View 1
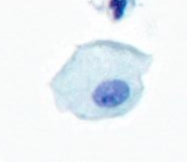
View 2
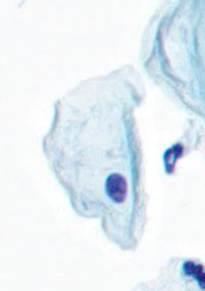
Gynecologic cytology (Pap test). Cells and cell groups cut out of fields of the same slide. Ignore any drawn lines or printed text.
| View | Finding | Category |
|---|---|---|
| 1 | ASC-US | epithelial cell abnormality, squamous |
| 2 | intermediate squamous cell(s) | normal cellular component |